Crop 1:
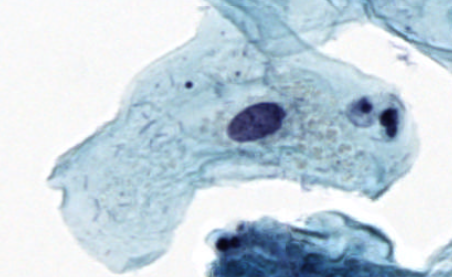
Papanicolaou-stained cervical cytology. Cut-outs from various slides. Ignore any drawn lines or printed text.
Intermediate squamous cell(s). Category: normal cellular component.
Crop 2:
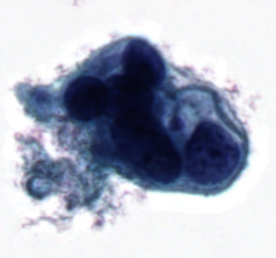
The finding here is adenocarcinoma, not otherwise specified.